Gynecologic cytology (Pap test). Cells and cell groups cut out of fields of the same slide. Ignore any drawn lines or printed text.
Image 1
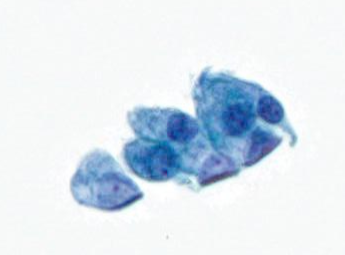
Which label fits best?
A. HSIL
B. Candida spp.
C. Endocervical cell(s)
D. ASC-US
C. Endocervical cell(s)
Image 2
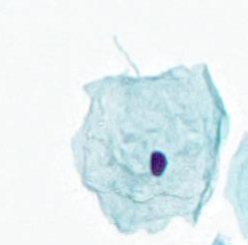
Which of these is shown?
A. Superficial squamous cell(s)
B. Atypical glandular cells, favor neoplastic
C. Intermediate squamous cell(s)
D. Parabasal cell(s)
A. Superficial squamous cell(s)